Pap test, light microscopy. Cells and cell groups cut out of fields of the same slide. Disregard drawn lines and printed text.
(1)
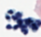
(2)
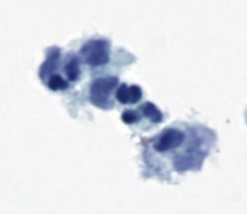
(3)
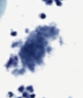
Image 1: polymorphonuclear neutrophil(s)
Image 2: polymorphonuclear neutrophil(s)
Image 3: bacteria morphologically consistent with Actinomyces spp.